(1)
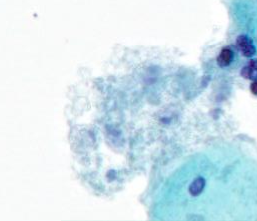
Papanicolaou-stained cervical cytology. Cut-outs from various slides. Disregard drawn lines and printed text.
Trichomonas vaginalis.
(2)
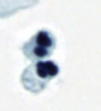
Neutrophil(s).
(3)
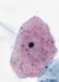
Seen here: superficial squamous cell(s) (category: normal cellular component).
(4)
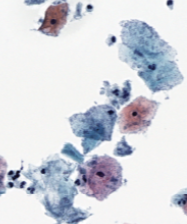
Gardnerella vaginalis.
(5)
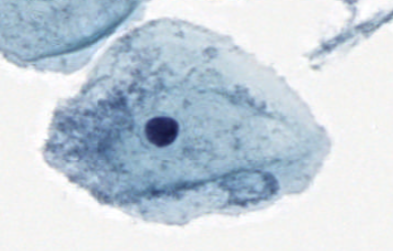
Interpretation: intermediate squamous cell(s).